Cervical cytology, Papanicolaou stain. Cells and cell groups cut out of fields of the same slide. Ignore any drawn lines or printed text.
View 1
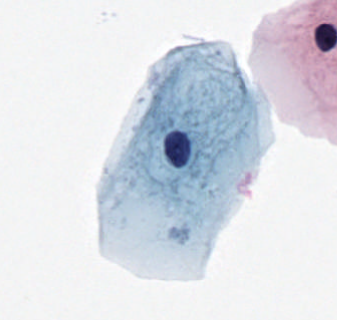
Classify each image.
This shows intermediate squamous cell(s).
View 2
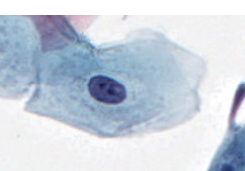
Interpretation: intermediate squamous cell(s).
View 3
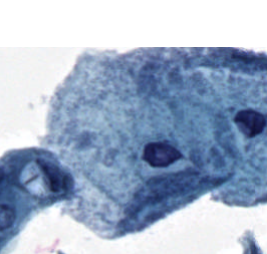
This shows Gardnerella vaginalis (shift in flora suggestive of bacterial vaginosis).
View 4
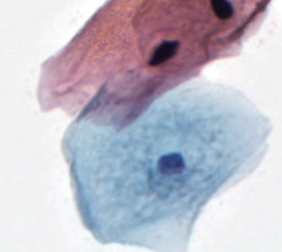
Seen here: superficial squamous cell(s) (category: normal cellular component).